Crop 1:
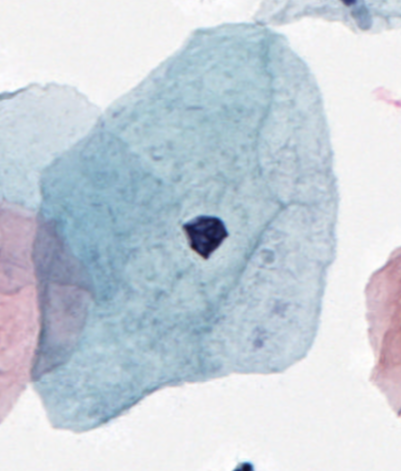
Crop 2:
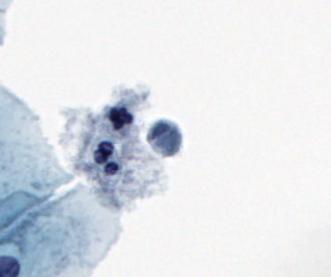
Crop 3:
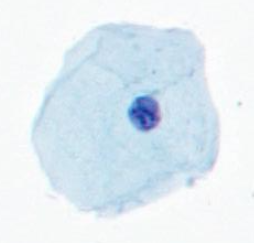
Gynecologic cytology (Pap test).
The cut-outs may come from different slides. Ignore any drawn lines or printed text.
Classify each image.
Crop 1: intermediate squamous cell(s)
Crop 2: Trichomonas vaginalis
Crop 3: intermediate squamous cell(s)